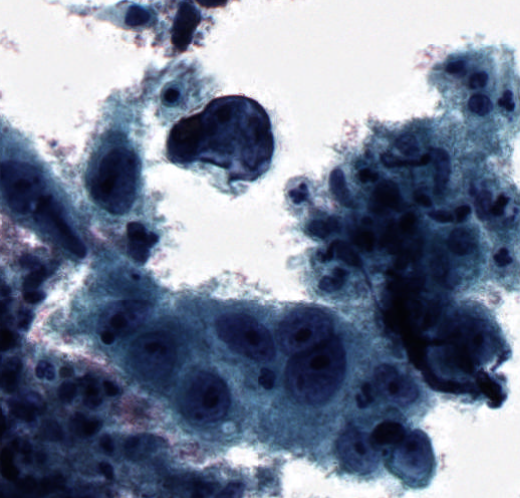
Papanicolaou-stained cervical cytology.
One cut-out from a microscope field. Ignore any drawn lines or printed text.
Seen here: adenocarcinoma, NOS (category: epithelial cell abnormality, glandular).